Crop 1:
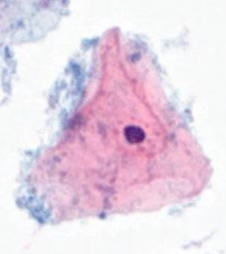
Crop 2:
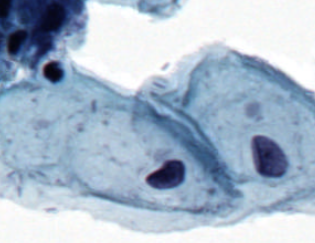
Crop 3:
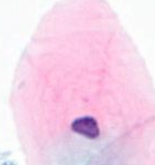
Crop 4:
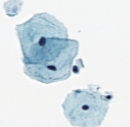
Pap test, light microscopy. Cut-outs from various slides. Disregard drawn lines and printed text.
Crop 1: superficial squamous cell(s)
Crop 2: intermediate squamous cell(s)
Crop 3: superficial squamous cell(s)
Crop 4: intermediate squamous cell(s)